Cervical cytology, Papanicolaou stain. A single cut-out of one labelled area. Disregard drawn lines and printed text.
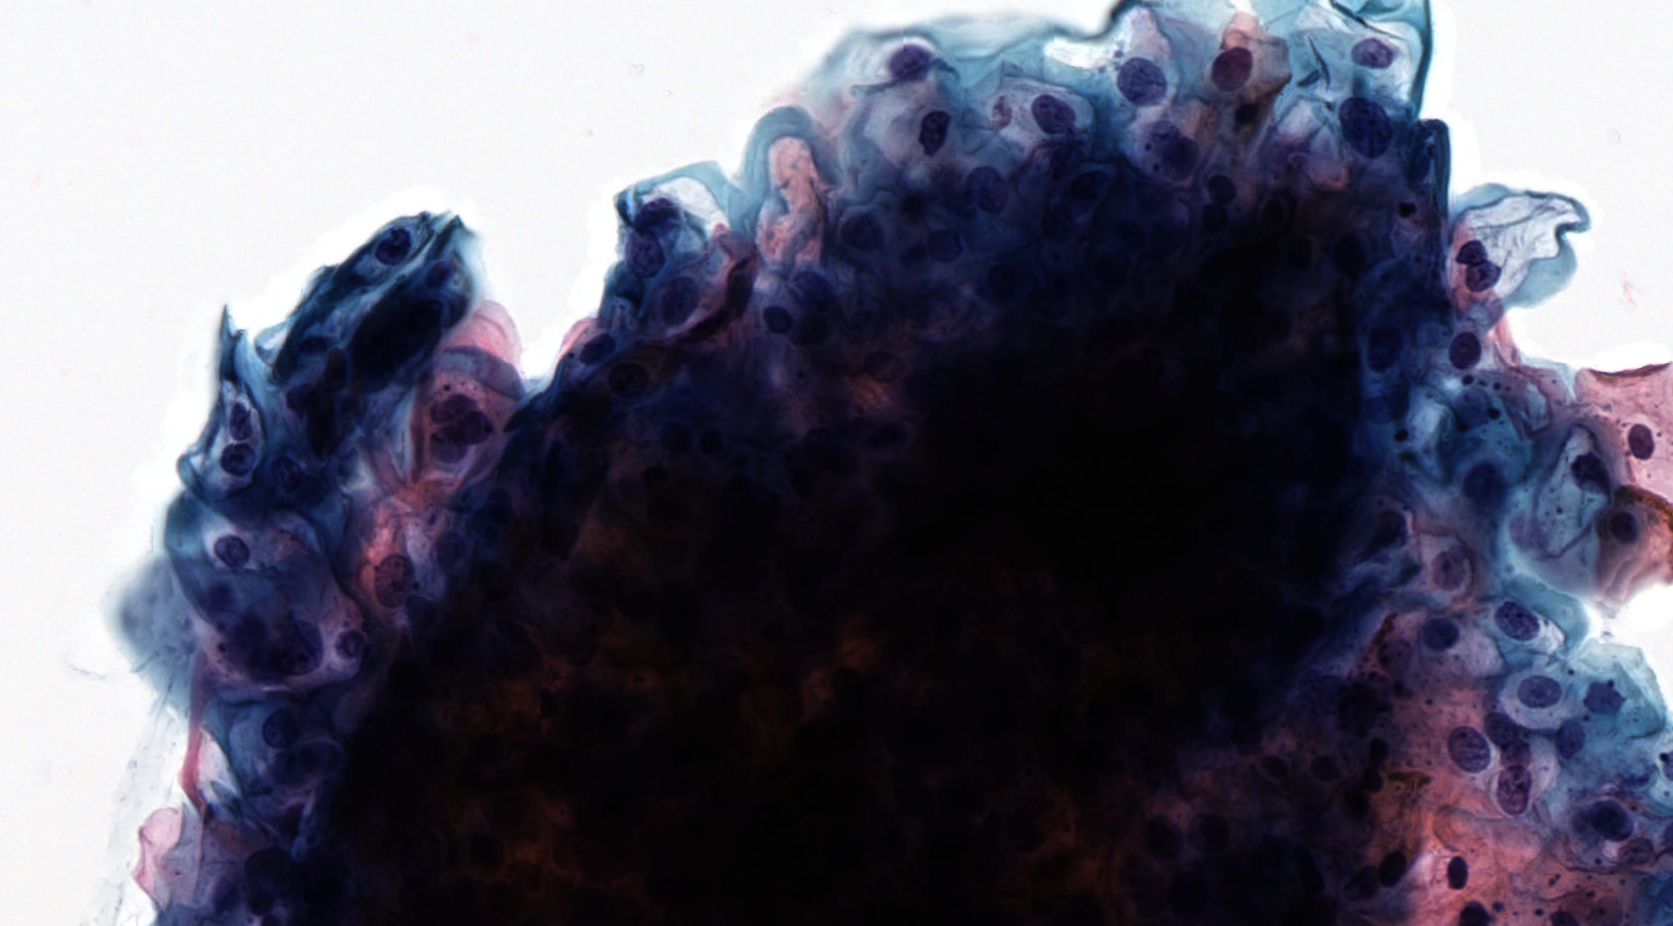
Finding: low-grade squamous intraepithelial lesion (LSIL)
Category: epithelial cell abnormality, squamous